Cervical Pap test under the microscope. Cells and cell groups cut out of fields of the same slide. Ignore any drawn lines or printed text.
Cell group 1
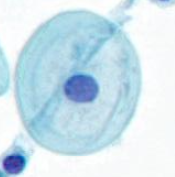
Interpretation: parabasal cell(s).
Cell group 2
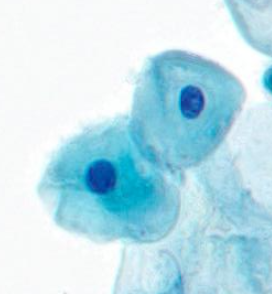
Seen here: squamous metaplasia (category: non-neoplastic finding).
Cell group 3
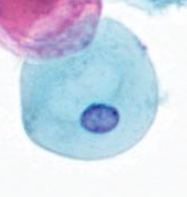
This shows intermediate squamous cell(s).
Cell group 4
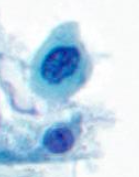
This shows atypical squamous cells, cannot exclude HSIL (ASC-H).